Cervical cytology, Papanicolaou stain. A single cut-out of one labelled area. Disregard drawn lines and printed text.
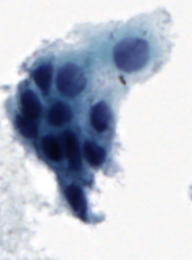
The finding here is squamous metaplasia.